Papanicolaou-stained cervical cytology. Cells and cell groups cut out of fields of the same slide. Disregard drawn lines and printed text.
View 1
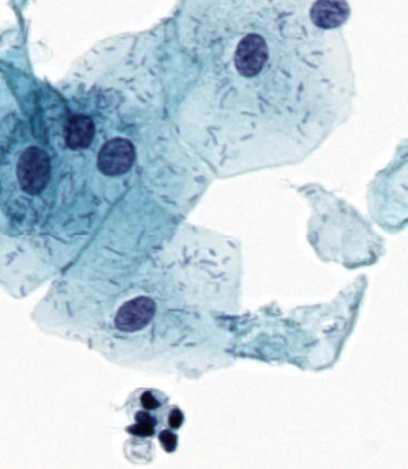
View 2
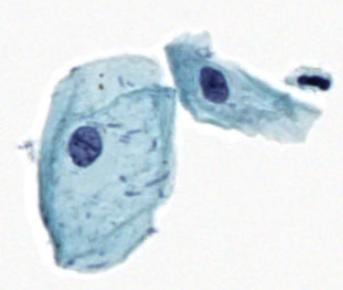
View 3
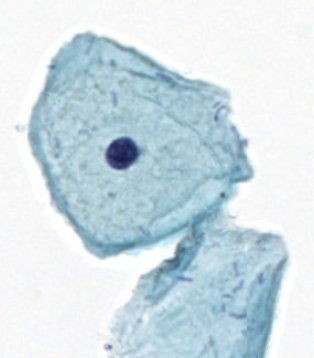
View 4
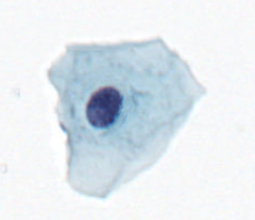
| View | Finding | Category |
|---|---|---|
| 1 | squamous cell(s) with repair | non-neoplastic finding |
| 2 | intermediate squamous cell(s) | normal cellular component |
| 3 | intermediate squamous cell(s) | normal cellular component |
| 4 | intermediate squamous cell(s) | normal cellular component |